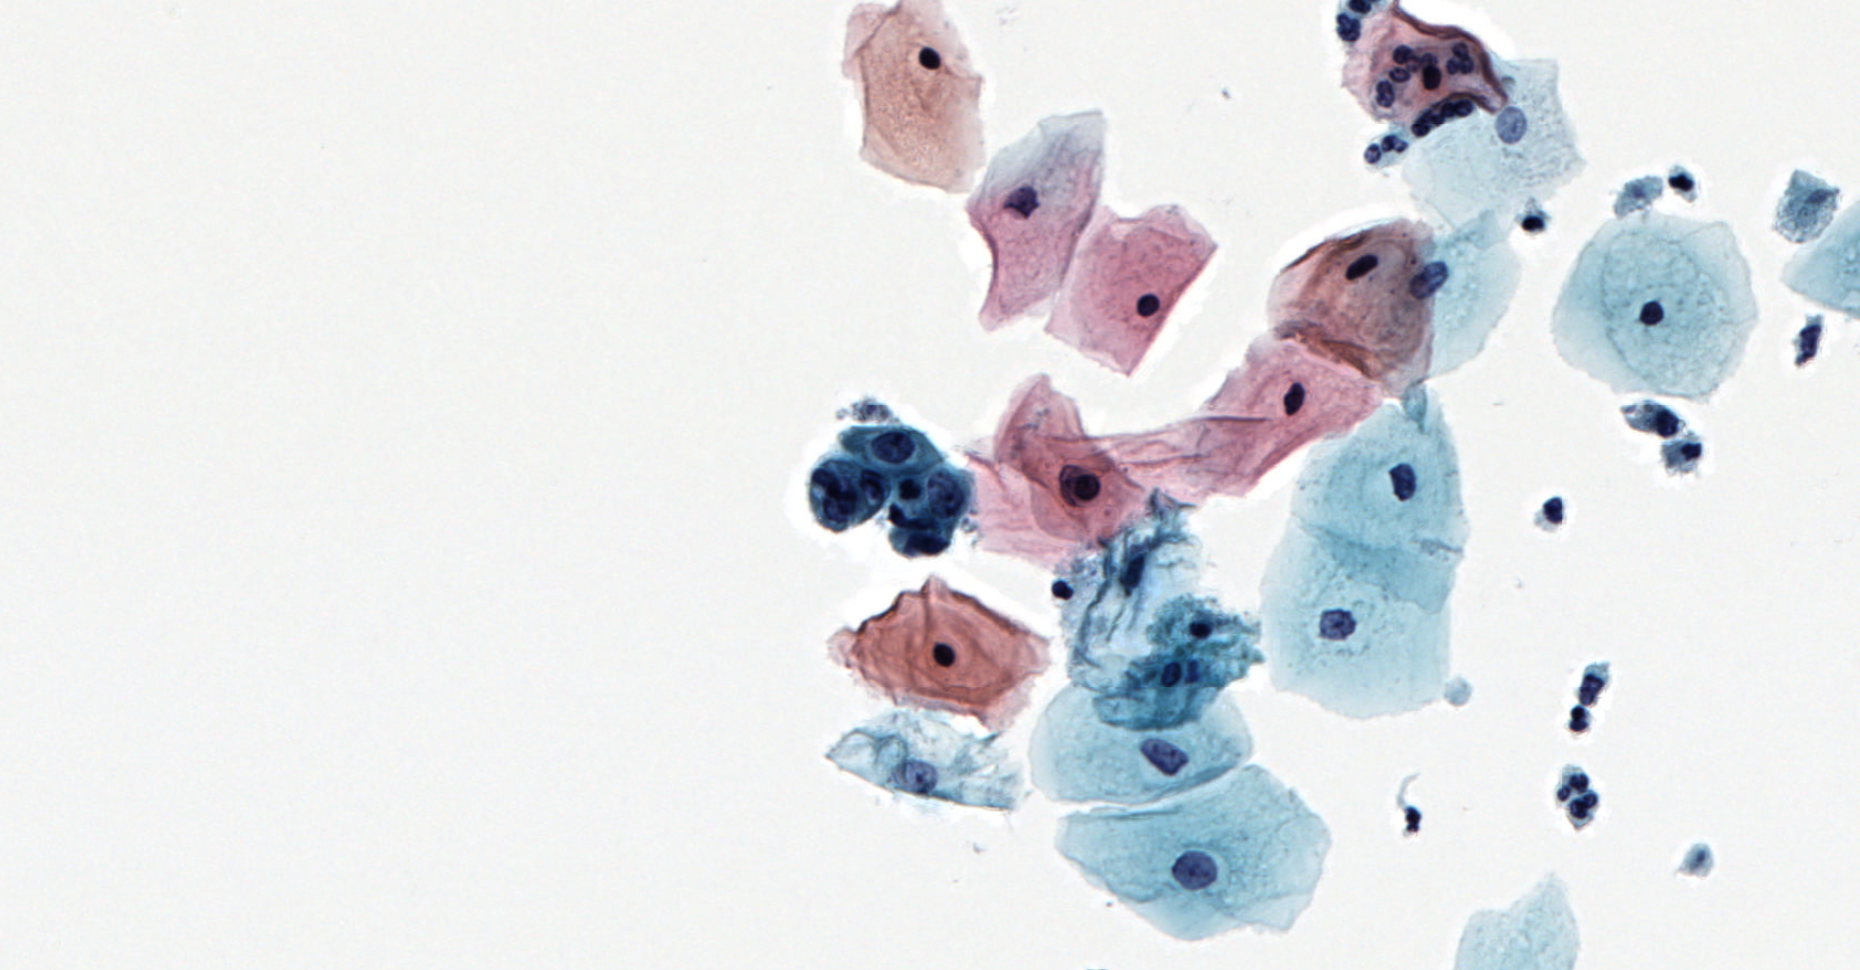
Cervical Pap test under the microscope.
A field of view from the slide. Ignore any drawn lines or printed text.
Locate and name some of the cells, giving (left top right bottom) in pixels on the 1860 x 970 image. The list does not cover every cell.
Superficial squamous cell(s) at (794 2 1004 167)
Superficial squamous cell(s) at (839 572 1038 758)
Superficial squamous cell(s) at (1036 187 1219 375)
Intermediate squamous cell(s) at (1038 735 1330 970)
Intermediate squamous cell(s) at (1244 475 1464 721)
Superficial squamous cell(s) at (1276 192 1446 378)
Superficial squamous cell(s) at (1321 0 1509 181)
Polymorphonuclear neutrophil(s) at (1495 656 1715 859)
Superficial squamous cell(s) at (1552 196 1781 425)